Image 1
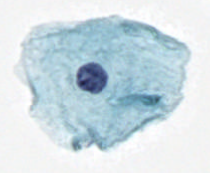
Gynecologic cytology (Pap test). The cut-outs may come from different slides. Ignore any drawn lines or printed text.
The finding here is intermediate squamous cell(s).
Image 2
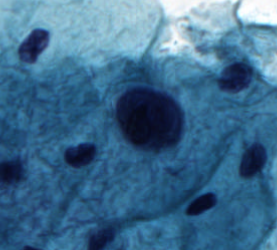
Seen here: LSIL (category: epithelial cell abnormality, squamous).
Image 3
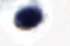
This shows lymphocyte(s).
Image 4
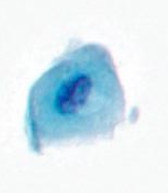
Read as squamous metaplasia.
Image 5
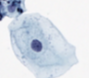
Read as intermediate squamous cell(s).
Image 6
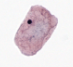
Interpretation: superficial squamous cell(s).
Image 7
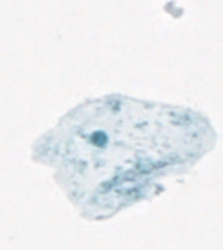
Superficial squamous cell(s).
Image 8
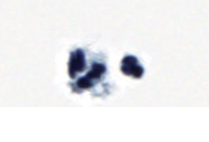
Interpretation: neutrophil(s).